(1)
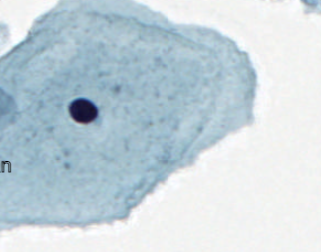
Pap test, light microscopy.
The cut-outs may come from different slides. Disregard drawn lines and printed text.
Read as superficial squamous cell(s).
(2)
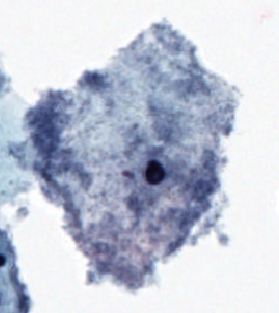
Seen here: Gardnerella vaginalis (category: organism).
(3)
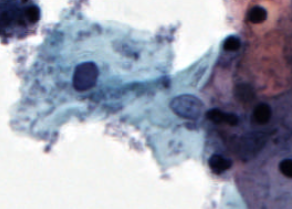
Seen here: Gardnerella vaginalis (category: organism).
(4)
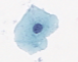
This shows intermediate squamous cell(s).
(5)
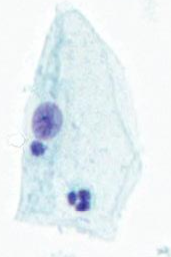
The finding here is intermediate squamous cell(s).
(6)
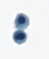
Seen here: parabasal cell(s) (category: normal cellular component).